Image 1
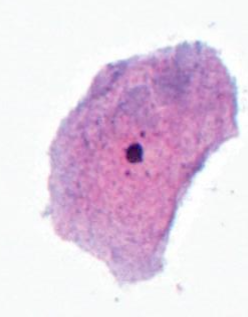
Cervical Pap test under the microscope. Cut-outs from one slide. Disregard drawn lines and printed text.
Interpretation: superficial squamous cell(s).
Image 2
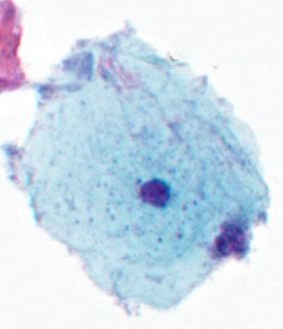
Read as superficial squamous cell(s).
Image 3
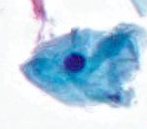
Read as intermediate squamous cell(s).
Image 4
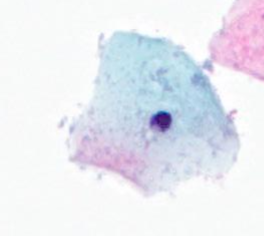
The finding here is superficial squamous cell(s).
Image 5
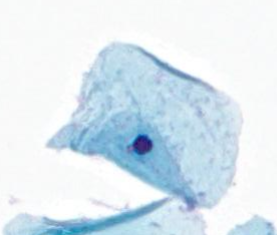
Superficial squamous cell(s).